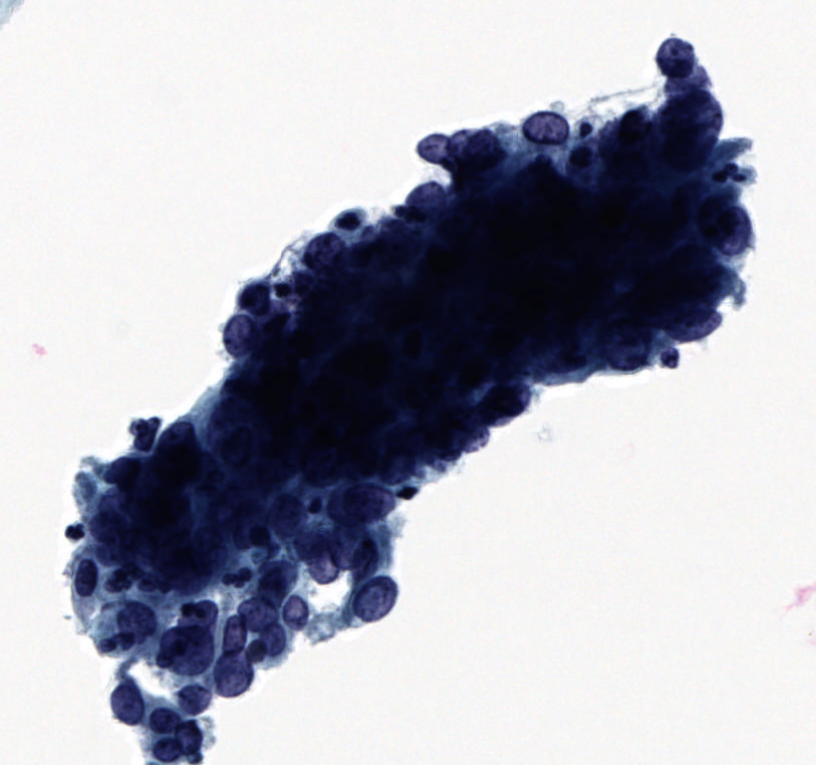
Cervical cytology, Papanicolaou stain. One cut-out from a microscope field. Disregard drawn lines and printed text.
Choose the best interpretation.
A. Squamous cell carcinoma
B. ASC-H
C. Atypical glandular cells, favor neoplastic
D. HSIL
D. HSIL